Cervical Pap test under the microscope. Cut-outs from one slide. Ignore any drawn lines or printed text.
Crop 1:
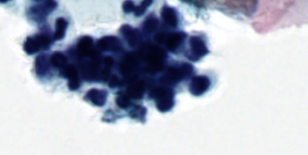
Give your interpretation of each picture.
Neutrophil(s).
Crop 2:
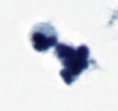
The finding here is neutrophil(s).
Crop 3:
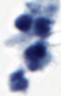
Read as neutrophil(s).
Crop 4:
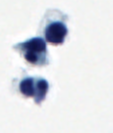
This shows neutrophil(s).
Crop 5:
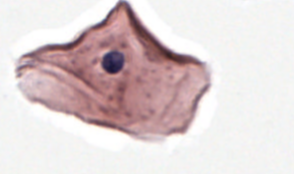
Superficial squamous cell(s). Category: normal cellular component.
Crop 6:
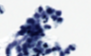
This shows neutrophil(s).
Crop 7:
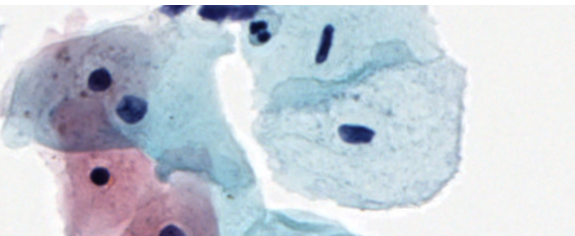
Superficial squamous cell(s).
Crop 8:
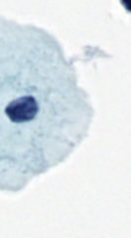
Seen here: intermediate squamous cell(s) (category: normal cellular component).